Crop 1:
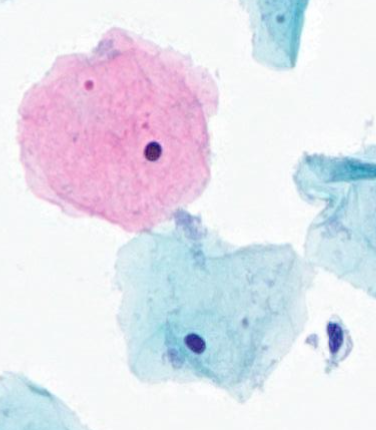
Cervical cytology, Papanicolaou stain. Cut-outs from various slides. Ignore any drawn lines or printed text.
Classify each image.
Superficial squamous cell(s).
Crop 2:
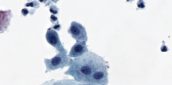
This shows squamous metaplasia.
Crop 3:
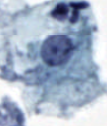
This shows intermediate squamous cell(s).